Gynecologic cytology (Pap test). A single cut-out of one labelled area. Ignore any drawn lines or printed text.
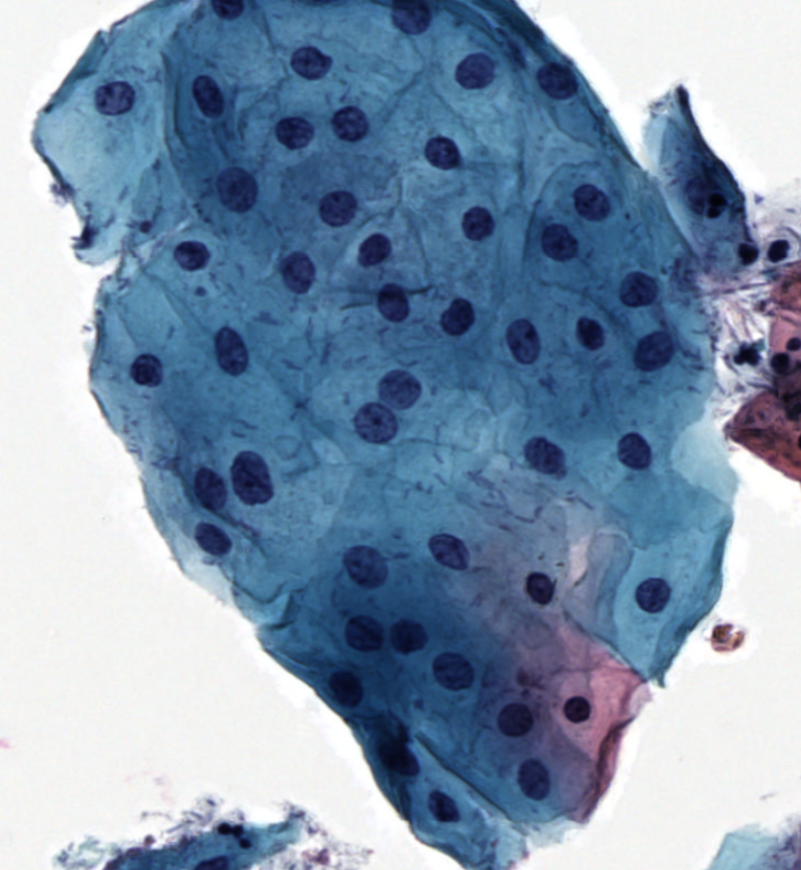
{"finding": "intermediate squamous cell(s)", "category": "normal cellular component"}